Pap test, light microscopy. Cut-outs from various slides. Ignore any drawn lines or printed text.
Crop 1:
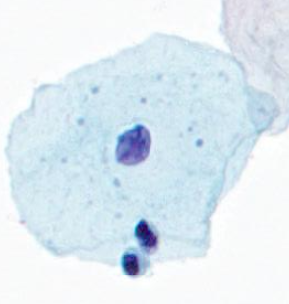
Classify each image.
This shows intermediate squamous cell(s).
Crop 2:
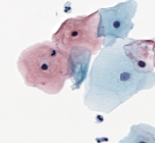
This shows superficial squamous cell(s).
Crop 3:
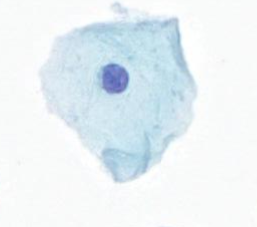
Seen here: intermediate squamous cell(s) (category: normal cellular component).
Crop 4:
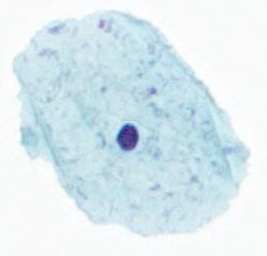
The finding here is superficial squamous cell(s).